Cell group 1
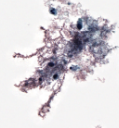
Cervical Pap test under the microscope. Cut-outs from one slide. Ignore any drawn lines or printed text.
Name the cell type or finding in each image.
Fungal organisms morphologically consistent with Candida spp.
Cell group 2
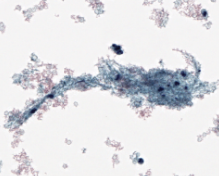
Seen here: fungal organisms morphologically consistent with Candida spp. (category: organism).
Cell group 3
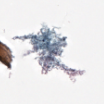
Interpretation: fungal organisms morphologically consistent with Candida spp.
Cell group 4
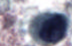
This shows atypical glandular cells, NOS.
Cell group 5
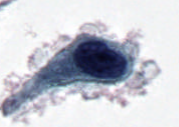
Atypical glandular cells, NOS.
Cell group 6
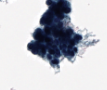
Read as atypical glandular cells, NOS.
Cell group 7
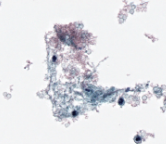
Seen here: fungal organisms morphologically consistent with Candida spp. (category: organism).
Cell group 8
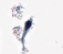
Atypical glandular cells, NOS. Category: epithelial cell abnormality, glandular.